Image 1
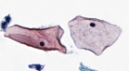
Cervical cytology, Papanicolaou stain.
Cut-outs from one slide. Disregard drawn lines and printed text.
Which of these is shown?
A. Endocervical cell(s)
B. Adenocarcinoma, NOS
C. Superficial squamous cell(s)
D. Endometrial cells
C. Superficial squamous cell(s)
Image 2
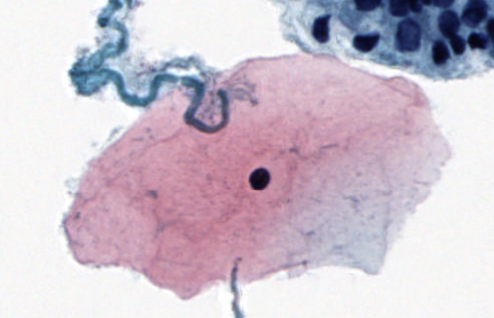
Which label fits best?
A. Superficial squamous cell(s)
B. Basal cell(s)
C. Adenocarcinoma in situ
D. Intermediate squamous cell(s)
A. Superficial squamous cell(s)
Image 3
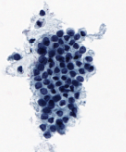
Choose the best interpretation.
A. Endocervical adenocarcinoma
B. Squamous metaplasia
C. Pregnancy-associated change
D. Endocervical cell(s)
D. Endocervical cell(s)